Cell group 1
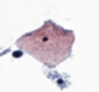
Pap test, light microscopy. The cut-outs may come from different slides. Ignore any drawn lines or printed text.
This shows superficial squamous cell(s).
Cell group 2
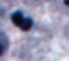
This shows neutrophil(s).
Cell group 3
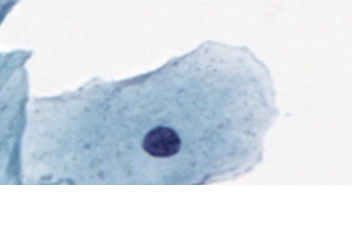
Intermediate squamous cell(s).
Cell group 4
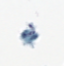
Trichomonas vaginalis.